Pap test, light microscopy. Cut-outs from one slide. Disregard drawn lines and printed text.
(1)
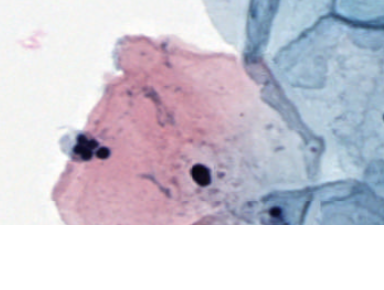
Seen here: superficial squamous cell(s) (category: normal cellular component).
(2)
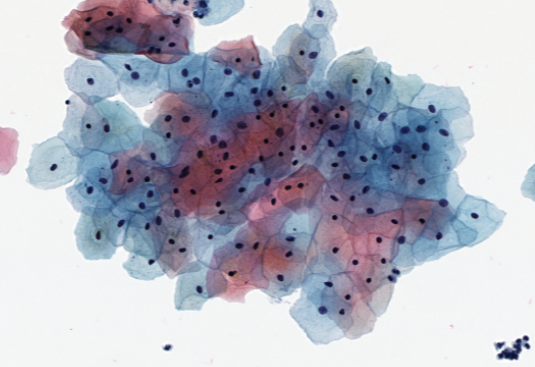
Seen here: intermediate squamous cell(s) (category: normal cellular component).
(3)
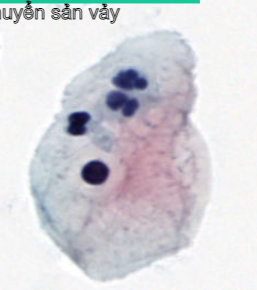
Superficial squamous cell(s).
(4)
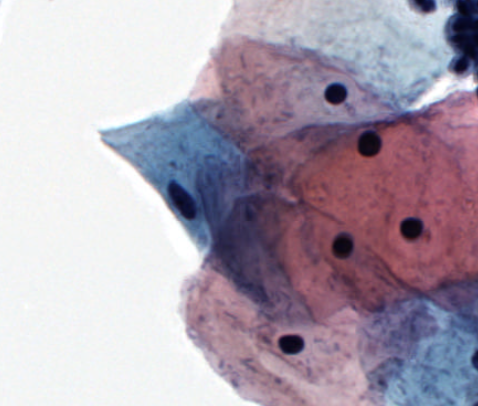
Read as superficial squamous cell(s).
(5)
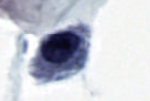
Squamous cell(s) with repair.